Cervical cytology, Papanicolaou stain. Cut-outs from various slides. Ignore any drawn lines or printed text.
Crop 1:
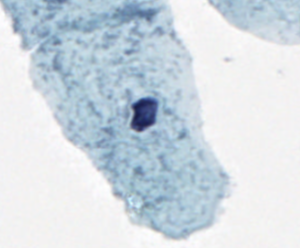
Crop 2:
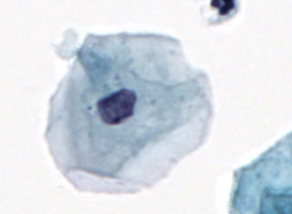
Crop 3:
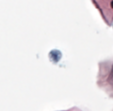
Crop 1: superficial squamous cell(s)
Crop 2: intermediate squamous cell(s)
Crop 3: Trichomonas vaginalis